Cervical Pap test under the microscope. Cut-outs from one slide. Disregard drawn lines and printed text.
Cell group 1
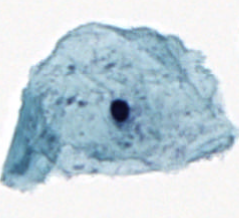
{"finding": "superficial squamous cell(s)", "category": "normal cellular component"}
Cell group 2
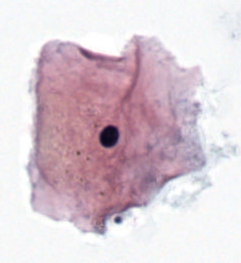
{"finding": "superficial squamous cell(s)", "category": "normal cellular component"}
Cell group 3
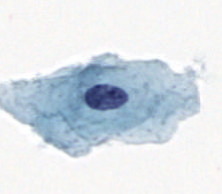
{"finding": "intermediate squamous cell(s)", "category": "normal cellular component"}
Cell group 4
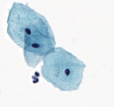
{"finding": "intermediate squamous cell(s)", "category": "normal cellular component"}